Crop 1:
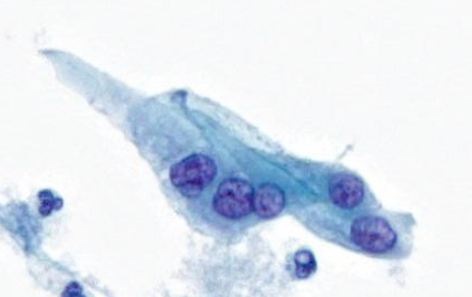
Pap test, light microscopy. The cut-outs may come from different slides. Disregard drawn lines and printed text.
Seen here: squamous metaplasia (category: non-neoplastic finding).
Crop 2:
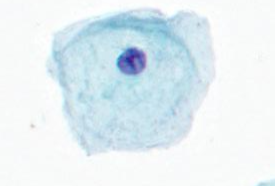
Interpretation: intermediate squamous cell(s).
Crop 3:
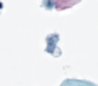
The finding here is Trichomonas vaginalis.
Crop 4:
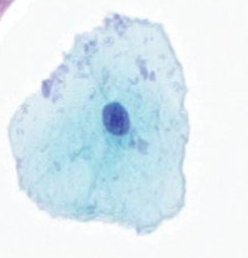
Interpretation: intermediate squamous cell(s).